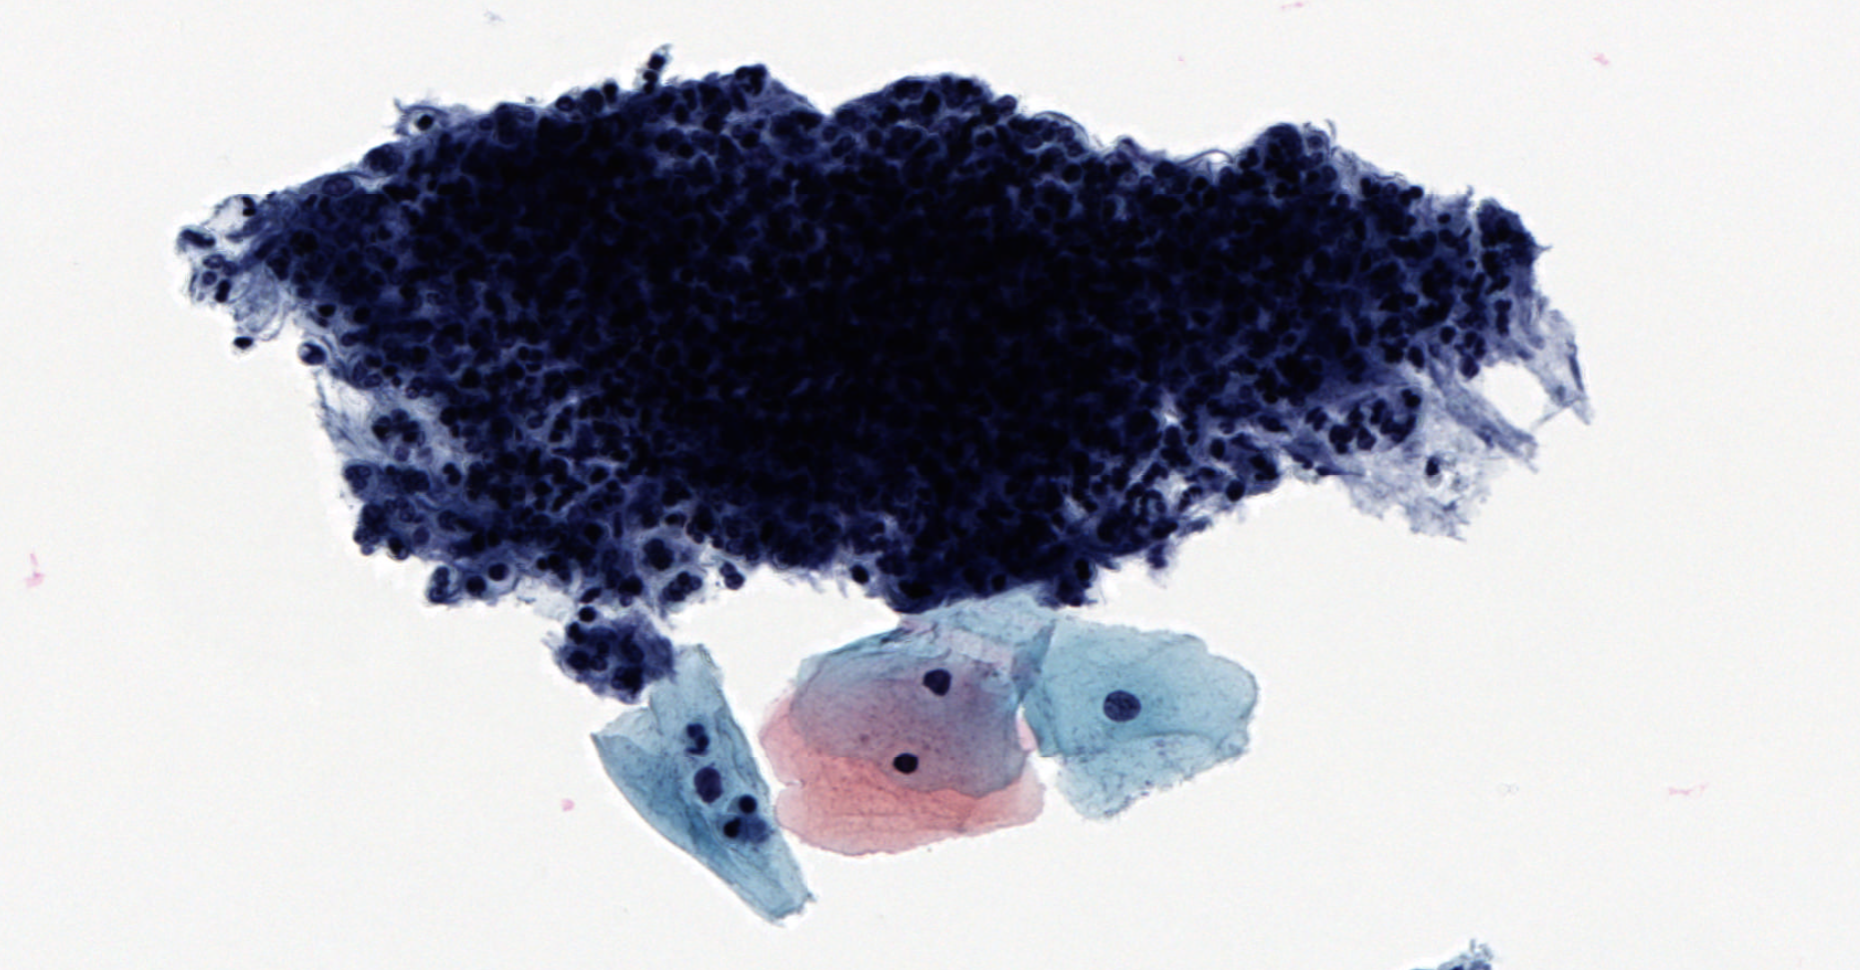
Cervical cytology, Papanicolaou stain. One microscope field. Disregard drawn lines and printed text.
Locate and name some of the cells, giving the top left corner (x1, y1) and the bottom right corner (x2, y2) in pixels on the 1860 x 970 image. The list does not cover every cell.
Superficial squamous cell(s) at x1=723, y1=598, x2=1036, y2=849
Intermediate squamous cell(s) at x1=1035, y1=584, x2=1291, y2=833